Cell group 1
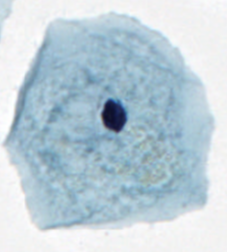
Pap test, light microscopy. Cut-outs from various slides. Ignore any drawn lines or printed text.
Finding: superficial squamous cell(s)
Category: normal cellular component
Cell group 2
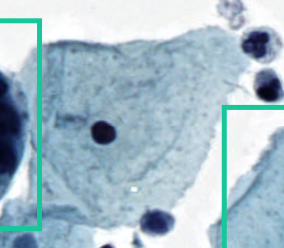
Finding: intermediate squamous cell(s)
Category: normal cellular component